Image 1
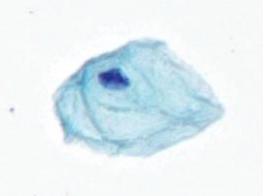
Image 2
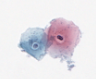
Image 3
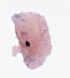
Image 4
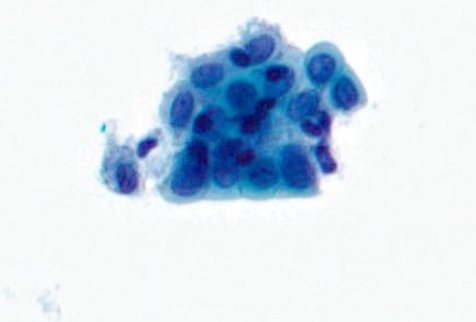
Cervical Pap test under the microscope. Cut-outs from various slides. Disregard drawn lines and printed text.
Image 1: intermediate squamous cell(s)
Image 2: squamous cell(s) with a perinuclear halo
Image 3: superficial squamous cell(s)
Image 4: parabasal cell(s)